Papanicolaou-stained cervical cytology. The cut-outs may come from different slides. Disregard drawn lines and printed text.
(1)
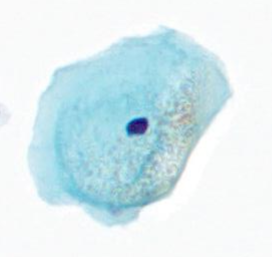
Interpretation: superficial squamous cell(s).
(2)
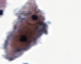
Shift in flora suggestive of bacterial vaginosis. Category: organism.
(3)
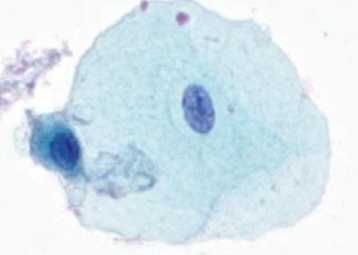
Seen here: intermediate squamous cell(s) (category: normal cellular component).
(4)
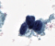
Read as ASC-H.